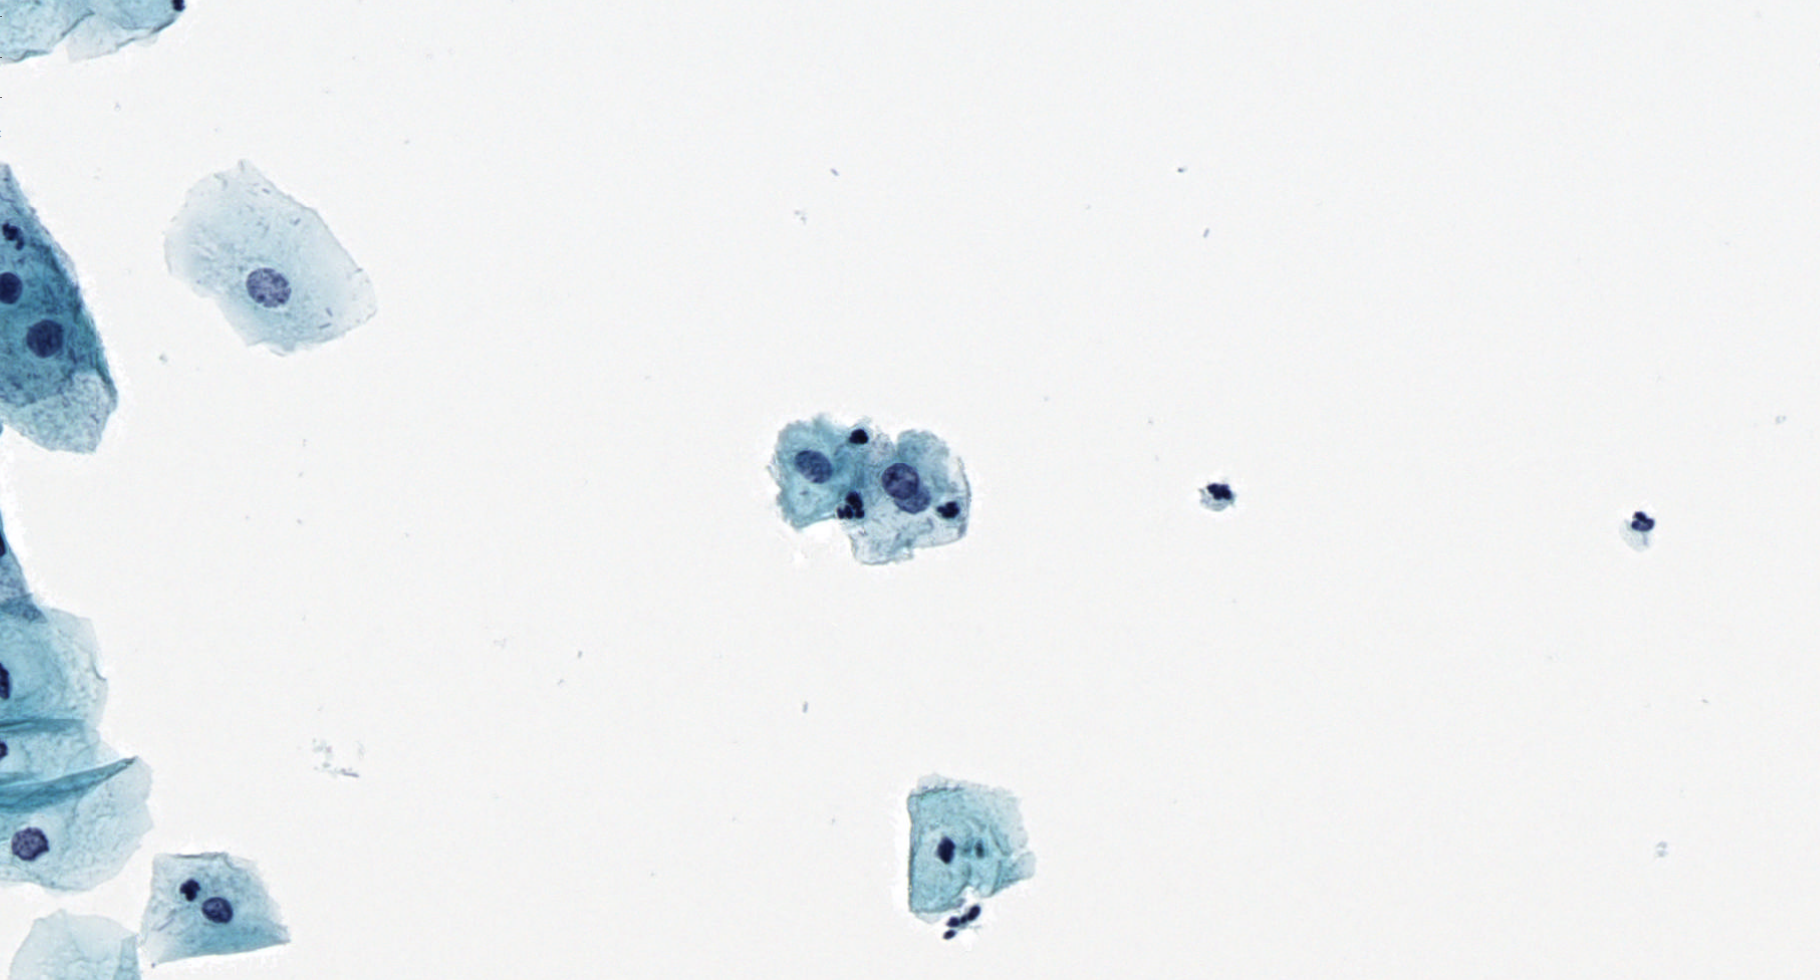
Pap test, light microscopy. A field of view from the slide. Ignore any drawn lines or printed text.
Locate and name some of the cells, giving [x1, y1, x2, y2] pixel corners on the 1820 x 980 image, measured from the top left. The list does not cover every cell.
1. Intermediate squamous cell(s): [115, 823, 315, 980]
2. Intermediate squamous cell(s): [132, 146, 429, 384]
3. Intermediate squamous cell(s): [747, 388, 994, 585]